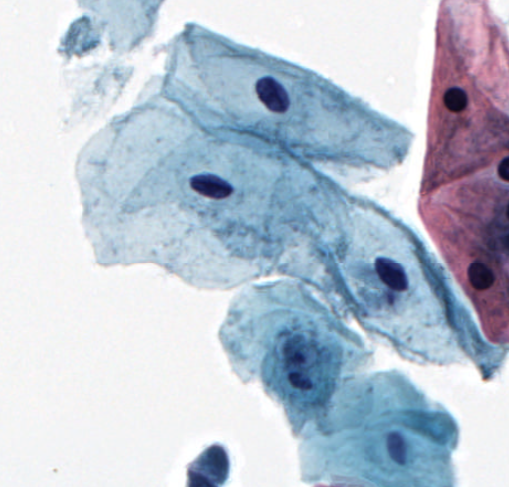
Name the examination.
Cervical Pap test under the microscope.
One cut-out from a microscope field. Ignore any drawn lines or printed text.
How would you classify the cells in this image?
Shift in flora suggestive of bacterial vaginosis. Category: organism.